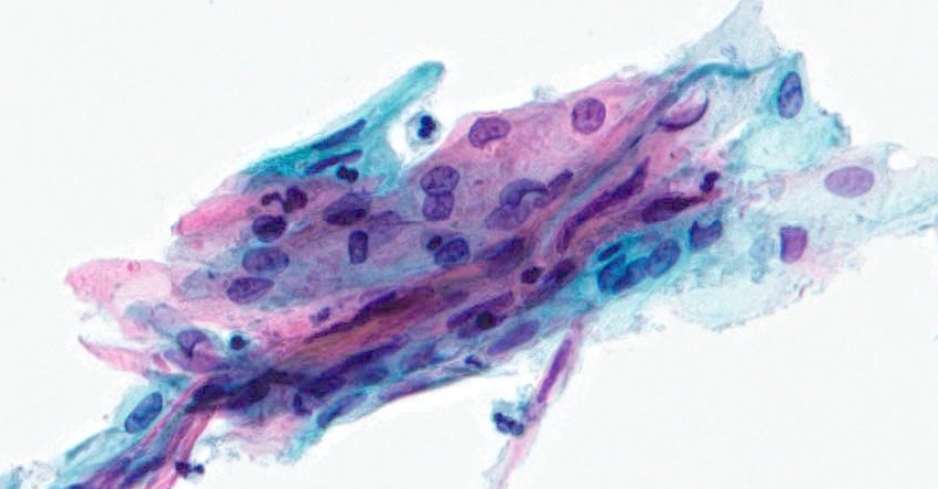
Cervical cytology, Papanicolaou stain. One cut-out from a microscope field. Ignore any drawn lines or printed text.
Interpretation: squamous cell(s) with repair.